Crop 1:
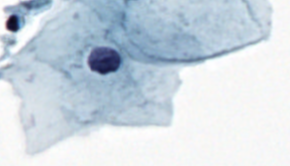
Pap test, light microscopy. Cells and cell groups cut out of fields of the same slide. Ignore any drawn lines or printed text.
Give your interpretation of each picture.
The finding here is intermediate squamous cell(s).
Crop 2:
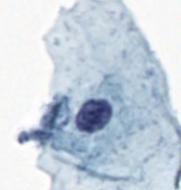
Intermediate squamous cell(s). Category: normal cellular component.
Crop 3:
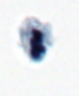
This shows neutrophil(s).
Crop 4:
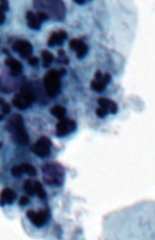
Read as neutrophil(s).
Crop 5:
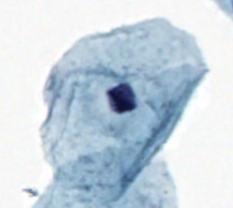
This shows superficial squamous cell(s).